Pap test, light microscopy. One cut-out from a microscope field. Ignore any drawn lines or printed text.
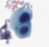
Seen here: squamous metaplasia (category: non-neoplastic finding).